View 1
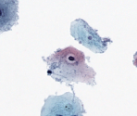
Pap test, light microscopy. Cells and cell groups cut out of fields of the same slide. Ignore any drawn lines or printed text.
Interpretation: squamous cell(s) with a perinuclear halo.
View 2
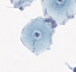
Interpretation: squamous cell(s) with a perinuclear halo.
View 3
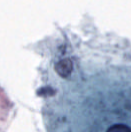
This shows Trichomonas vaginalis.
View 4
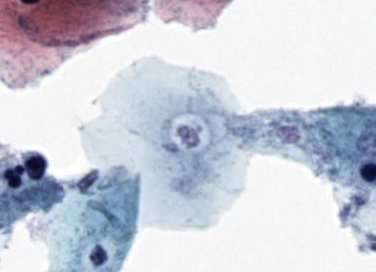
Interpretation: squamous cell(s) with a perinuclear halo.
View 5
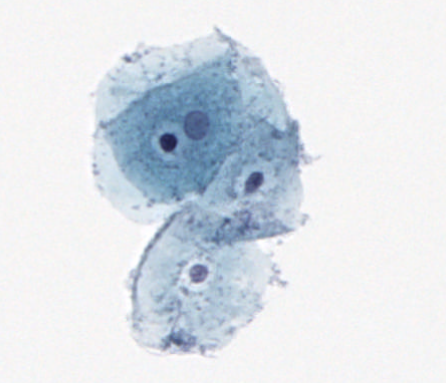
Squamous cell(s) with a perinuclear halo.